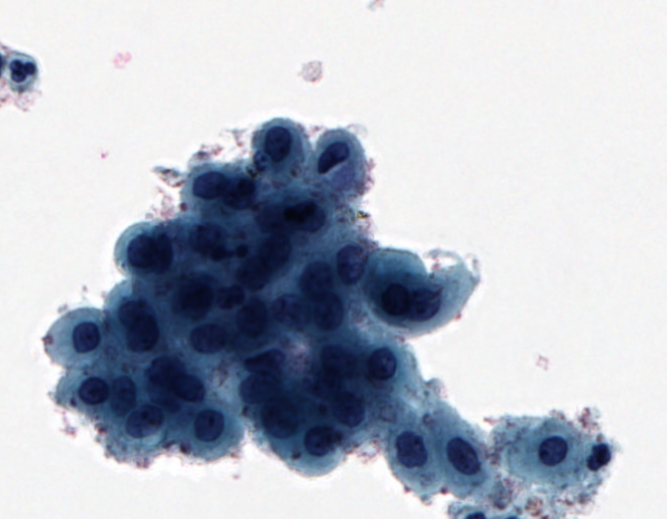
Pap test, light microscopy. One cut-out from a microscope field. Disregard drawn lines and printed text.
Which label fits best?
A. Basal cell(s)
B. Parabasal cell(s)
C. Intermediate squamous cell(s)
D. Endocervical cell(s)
B. Parabasal cell(s)